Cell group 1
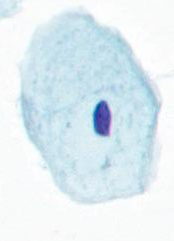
Cervical Pap test under the microscope.
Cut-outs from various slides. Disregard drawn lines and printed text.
{"finding": "superficial squamous cell(s)", "category": "normal cellular component"}
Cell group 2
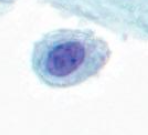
{"finding": "ASC-H", "category": "epithelial cell abnormality, squamous"}
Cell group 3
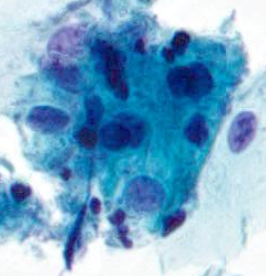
{"finding": "endocervical cells with repair", "category": "non-neoplastic finding"}
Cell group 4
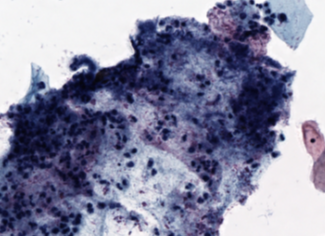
{"finding": "Gardnerella vaginalis", "category": "organism"}
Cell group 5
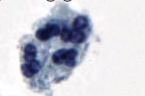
{"finding": "neutrophil(s)"}